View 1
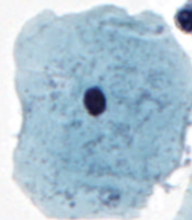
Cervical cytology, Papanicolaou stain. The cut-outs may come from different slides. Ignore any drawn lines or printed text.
{"finding": "superficial squamous cell(s)", "category": "normal cellular component"}
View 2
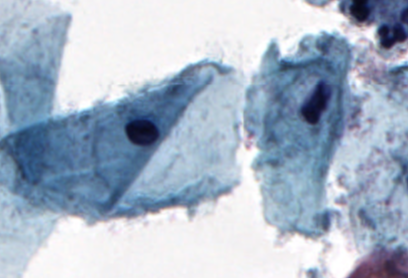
{"finding": "superficial squamous cell(s)", "category": "normal cellular component"}
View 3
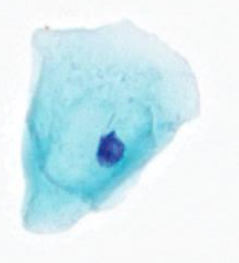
{"finding": "superficial squamous cell(s)", "category": "normal cellular component"}
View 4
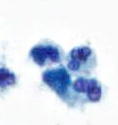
{"finding": "neutrophil(s)"}
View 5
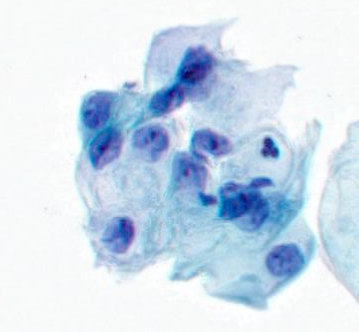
{"finding": "squamous cell(s) with repair", "category": "non-neoplastic finding"}